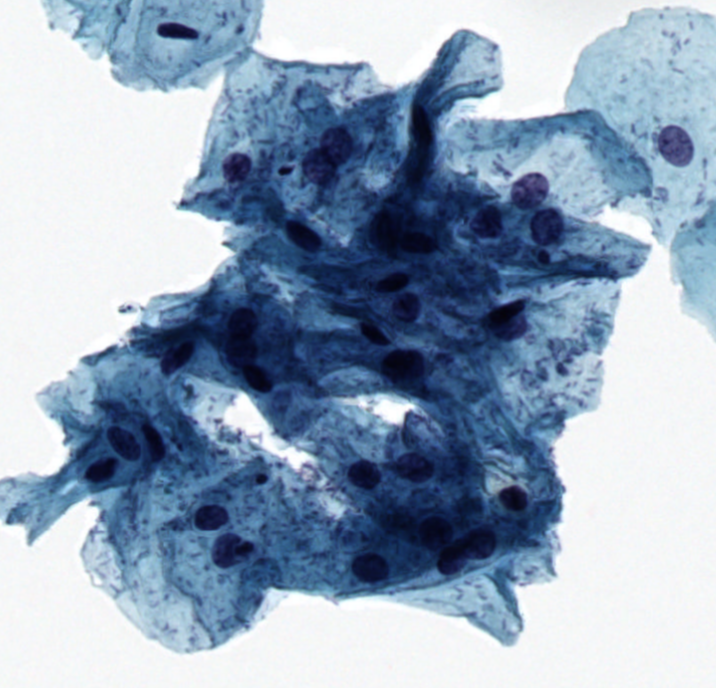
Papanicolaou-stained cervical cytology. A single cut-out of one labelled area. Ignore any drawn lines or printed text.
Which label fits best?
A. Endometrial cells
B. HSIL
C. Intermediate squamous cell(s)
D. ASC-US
C. Intermediate squamous cell(s)